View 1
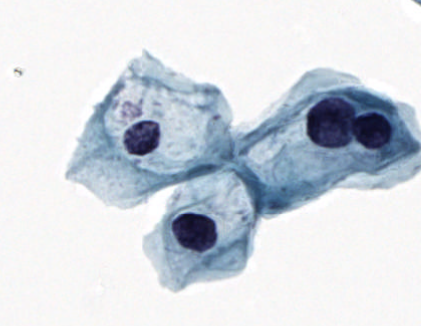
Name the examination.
Pap test, light microscopy.
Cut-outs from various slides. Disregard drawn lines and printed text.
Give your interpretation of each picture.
This shows low-grade squamous intraepithelial lesion (LSIL).
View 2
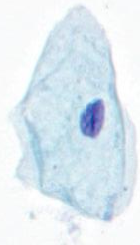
The finding here is intermediate squamous cell(s).
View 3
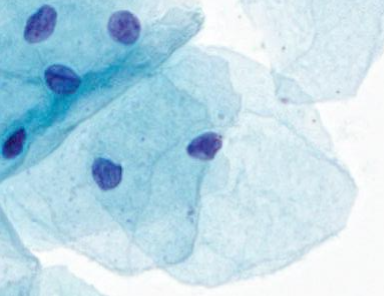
This shows intermediate squamous cell(s).